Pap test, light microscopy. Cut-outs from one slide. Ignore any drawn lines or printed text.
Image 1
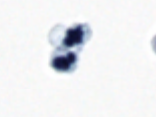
The finding here is polymorphonuclear neutrophil(s).
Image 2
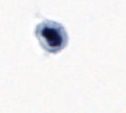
Polymorphonuclear neutrophil(s).
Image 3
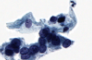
Read as atypical squamous cells, cannot exclude HSIL (ASC-H).
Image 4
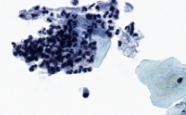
Polymorphonuclear neutrophil(s).
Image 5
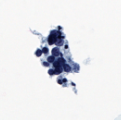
Interpretation: high-grade squamous intraepithelial lesion (HSIL).
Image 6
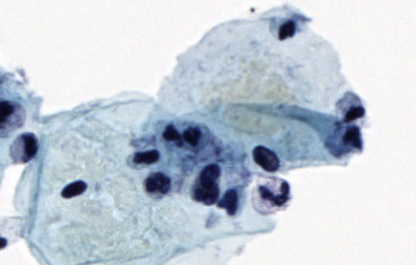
The finding here is intermediate squamous cell(s).
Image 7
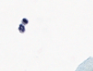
Polymorphonuclear neutrophil(s).
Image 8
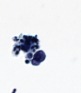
Interpretation: high-grade squamous intraepithelial lesion (HSIL).